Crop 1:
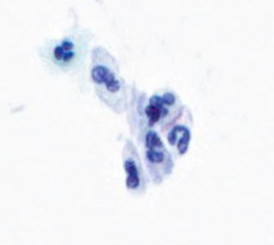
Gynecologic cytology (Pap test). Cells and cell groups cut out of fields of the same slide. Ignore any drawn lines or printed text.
{"finding": "neutrophil(s)"}
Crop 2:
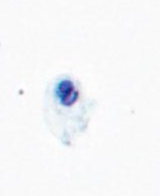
{"finding": "neutrophil(s)"}
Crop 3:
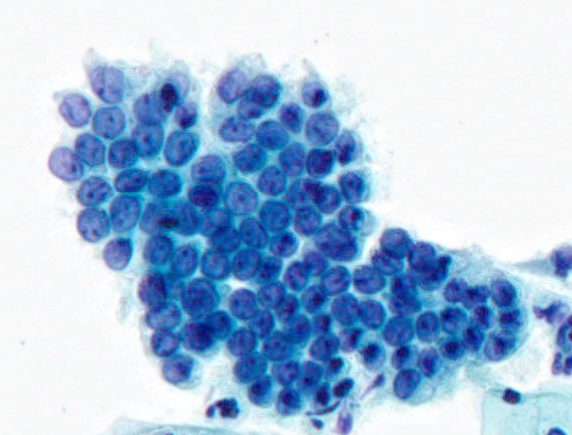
{"finding": "endocervical cell(s)", "category": "normal cellular component"}
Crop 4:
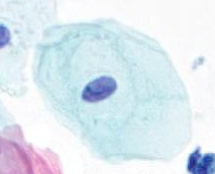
{"finding": "intermediate squamous cell(s)", "category": "normal cellular component"}
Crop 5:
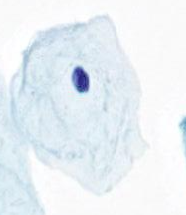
{"finding": "superficial squamous cell(s)", "category": "normal cellular component"}